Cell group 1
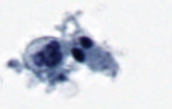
Papanicolaou-stained cervical cytology.
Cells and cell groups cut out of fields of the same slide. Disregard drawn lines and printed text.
Read as neutrophil(s).
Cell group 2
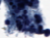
This shows neutrophil(s).
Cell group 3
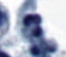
Read as neutrophil(s).
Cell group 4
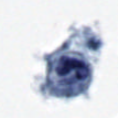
This shows neutrophil(s).
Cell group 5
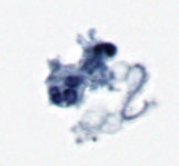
This shows neutrophil(s).